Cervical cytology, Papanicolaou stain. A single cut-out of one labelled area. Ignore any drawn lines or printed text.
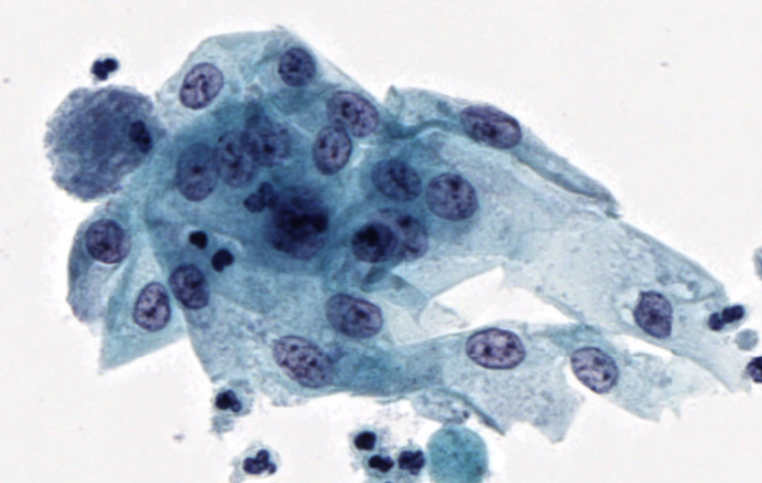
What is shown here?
Intermediate squamous cell(s).